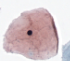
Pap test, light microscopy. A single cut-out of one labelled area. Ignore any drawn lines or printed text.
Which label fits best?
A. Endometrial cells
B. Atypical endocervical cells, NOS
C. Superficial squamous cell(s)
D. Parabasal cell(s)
C. Superficial squamous cell(s)